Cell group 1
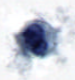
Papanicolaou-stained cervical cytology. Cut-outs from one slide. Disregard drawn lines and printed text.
Finding: polymorphonuclear neutrophil(s)
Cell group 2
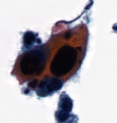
Finding: high-grade squamous intraepithelial lesion (HSIL)
Category: epithelial cell abnormality, squamous
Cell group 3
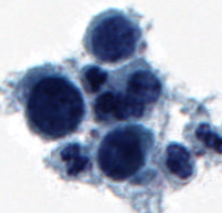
Finding: ASC-H
Category: epithelial cell abnormality, squamous
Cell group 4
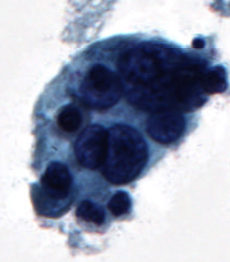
Finding: ASC-H
Category: epithelial cell abnormality, squamous
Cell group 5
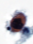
Finding: high-grade squamous intraepithelial lesion (HSIL)
Category: epithelial cell abnormality, squamous